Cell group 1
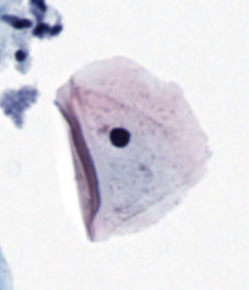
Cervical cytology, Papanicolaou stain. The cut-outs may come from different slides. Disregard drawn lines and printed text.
The finding here is superficial squamous cell(s).
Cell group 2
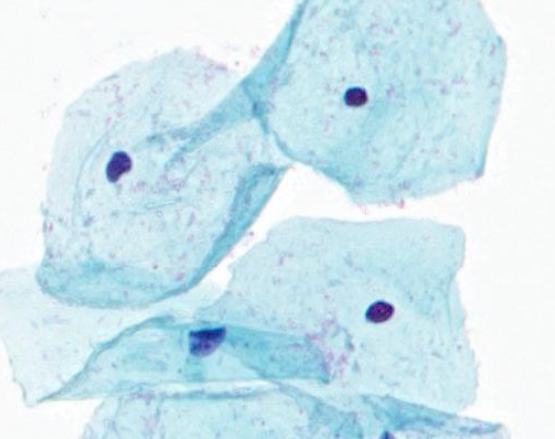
This shows superficial squamous cell(s).
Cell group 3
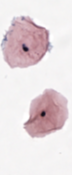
Superficial squamous cell(s). Category: normal cellular component.
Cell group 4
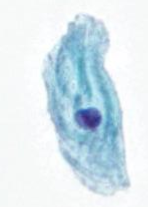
This shows superficial squamous cell(s).
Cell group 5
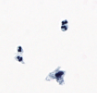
This shows polymorphonuclear neutrophil(s).
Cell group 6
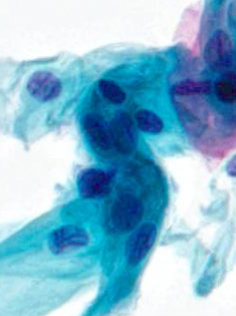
The finding here is intermediate squamous cell(s).